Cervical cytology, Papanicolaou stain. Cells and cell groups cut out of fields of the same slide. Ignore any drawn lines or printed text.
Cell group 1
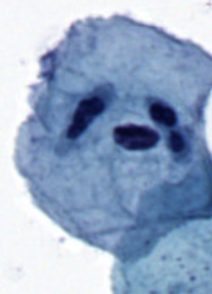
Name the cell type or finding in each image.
Intermediate squamous cell(s).
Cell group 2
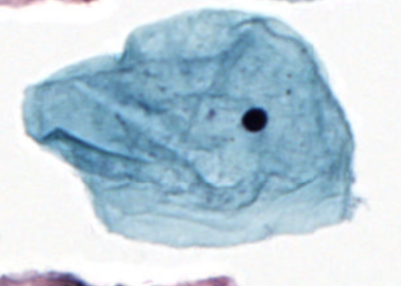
The finding here is superficial squamous cell(s).